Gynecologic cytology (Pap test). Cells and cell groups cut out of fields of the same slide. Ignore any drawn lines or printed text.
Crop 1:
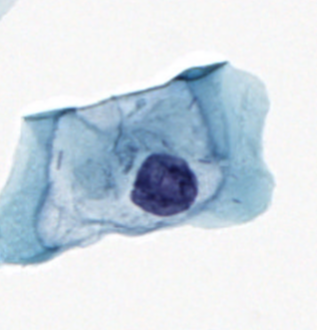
Read as LSIL.
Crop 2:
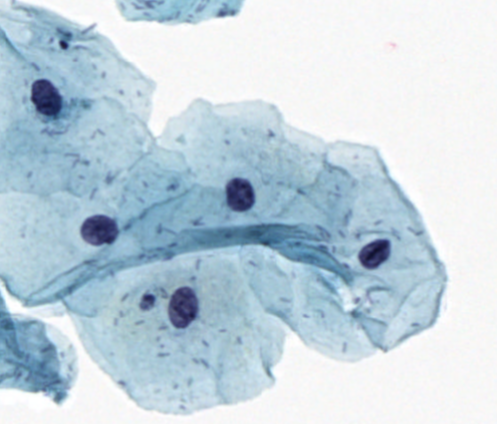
Intermediate squamous cell(s). Category: normal cellular component.
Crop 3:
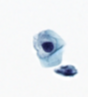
Interpretation: atypical squamous cells of undetermined significance (ASC-US).
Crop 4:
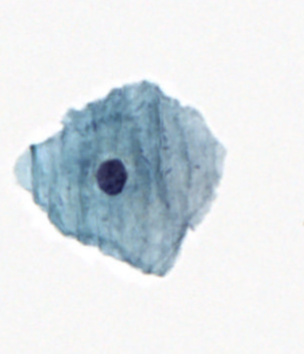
Intermediate squamous cell(s). Category: normal cellular component.
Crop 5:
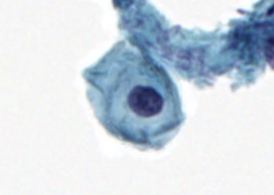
Read as atypical squamous cells of undetermined significance (ASC-US).
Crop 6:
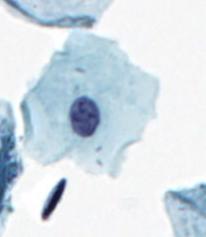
Read as intermediate squamous cell(s).
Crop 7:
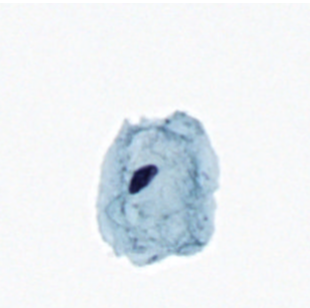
Superficial squamous cell(s). Category: normal cellular component.
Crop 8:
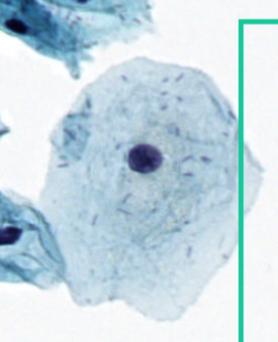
Seen here: intermediate squamous cell(s) (category: normal cellular component).